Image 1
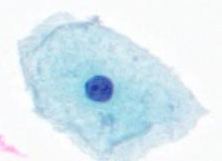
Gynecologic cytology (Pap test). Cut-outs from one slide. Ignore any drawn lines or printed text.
Intermediate squamous cell(s).
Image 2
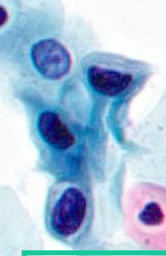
High-grade squamous intraepithelial lesion (HSIL).
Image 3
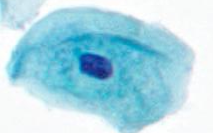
Intermediate squamous cell(s).
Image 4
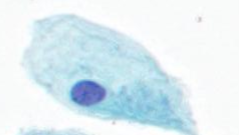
The finding here is intermediate squamous cell(s).
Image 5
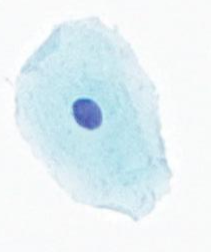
This shows intermediate squamous cell(s).